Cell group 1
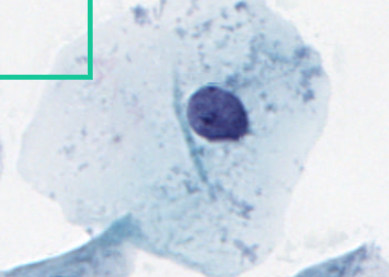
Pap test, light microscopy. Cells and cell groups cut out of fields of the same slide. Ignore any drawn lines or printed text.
This shows intermediate squamous cell(s).
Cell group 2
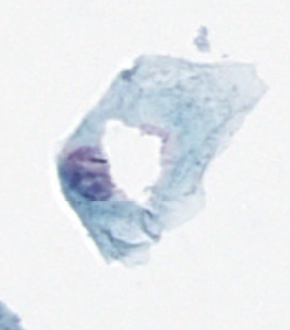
Seen here: intermediate squamous cell(s) (category: normal cellular component).
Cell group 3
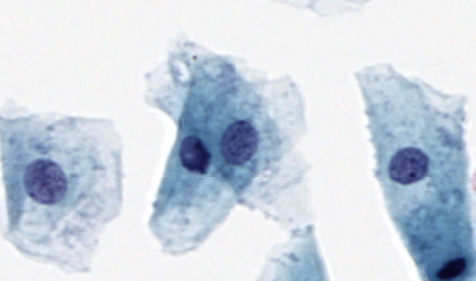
The finding here is intermediate squamous cell(s).
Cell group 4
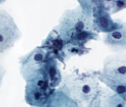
This shows Candida spp.
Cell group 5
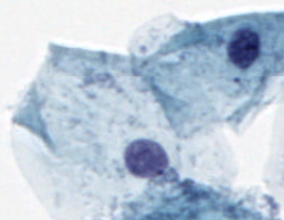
Intermediate squamous cell(s). Category: normal cellular component.
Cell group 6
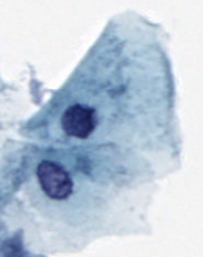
The finding here is intermediate squamous cell(s).
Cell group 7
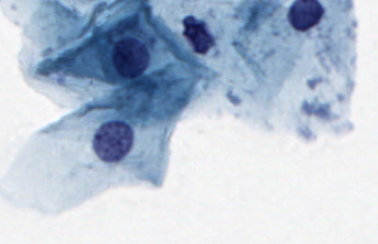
This shows intermediate squamous cell(s).
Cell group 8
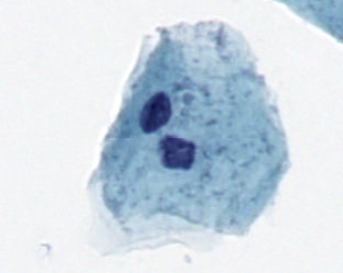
This shows intermediate squamous cell(s).